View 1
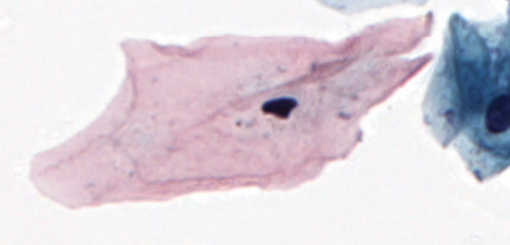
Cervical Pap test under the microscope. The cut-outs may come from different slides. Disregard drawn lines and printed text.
This shows superficial squamous cell(s).
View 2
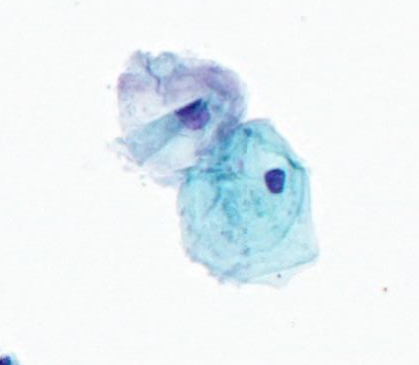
Intermediate squamous cell(s). Category: normal cellular component.
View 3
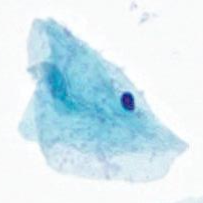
Intermediate squamous cell(s).
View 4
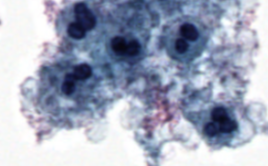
Neutrophil(s).
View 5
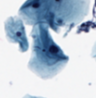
This shows intermediate squamous cell(s).
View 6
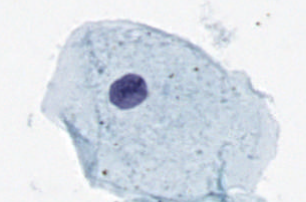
The finding here is intermediate squamous cell(s).